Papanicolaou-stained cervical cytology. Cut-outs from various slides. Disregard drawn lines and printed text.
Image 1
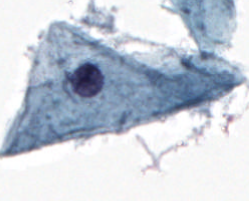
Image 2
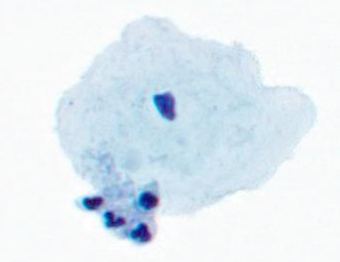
Image 1: intermediate squamous cell(s)
Image 2: superficial squamous cell(s)